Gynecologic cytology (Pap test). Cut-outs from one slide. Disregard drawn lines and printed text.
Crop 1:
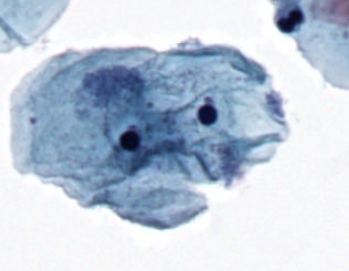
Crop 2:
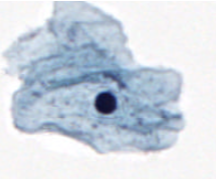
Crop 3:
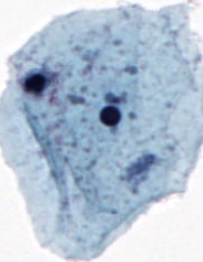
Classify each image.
Crop 1: superficial squamous cell(s)
Crop 2: superficial squamous cell(s)
Crop 3: superficial squamous cell(s)